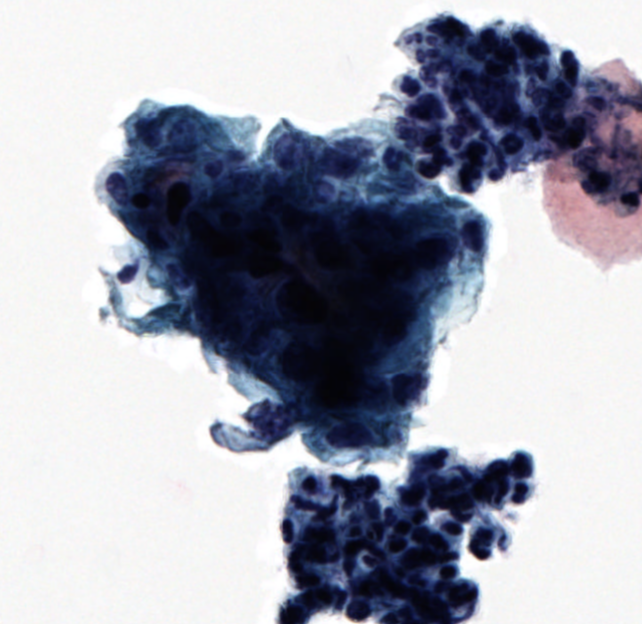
Pap test, light microscopy.
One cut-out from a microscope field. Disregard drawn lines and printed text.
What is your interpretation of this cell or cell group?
The finding here is low-grade squamous intraepithelial lesion (LSIL).